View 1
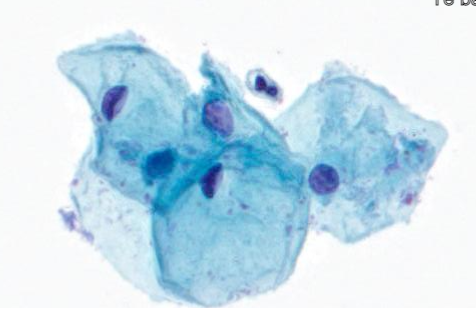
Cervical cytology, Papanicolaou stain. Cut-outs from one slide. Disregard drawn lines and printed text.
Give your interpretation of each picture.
Interpretation: intermediate squamous cell(s).
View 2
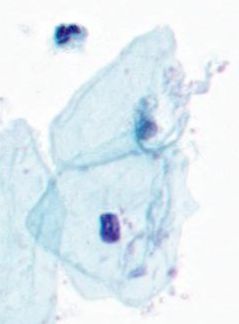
Intermediate squamous cell(s).
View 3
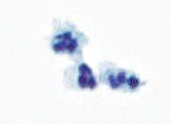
The finding here is polymorphonuclear neutrophil(s).
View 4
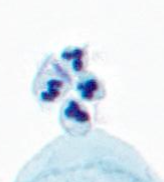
The finding here is polymorphonuclear neutrophil(s).